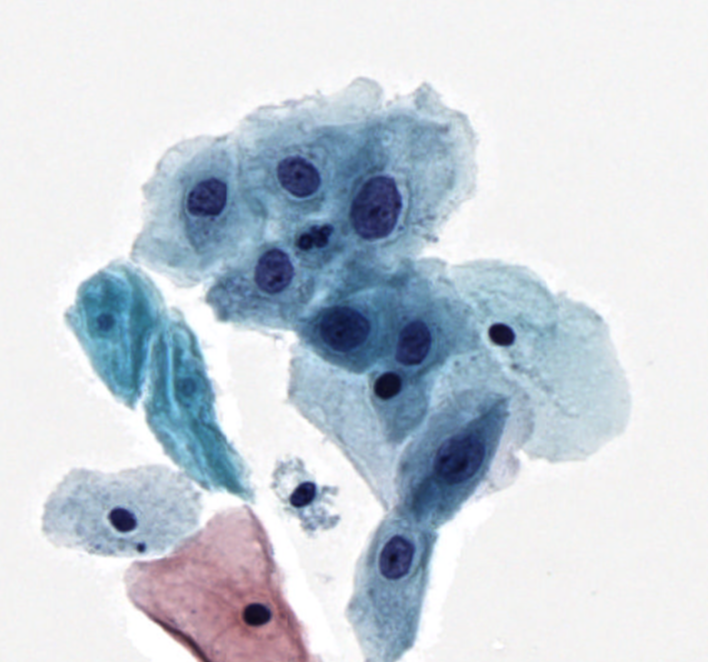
Cervical cytology, Papanicolaou stain.
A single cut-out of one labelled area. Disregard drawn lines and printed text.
Squamous metaplasia.